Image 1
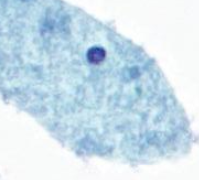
Cervical cytology, Papanicolaou stain.
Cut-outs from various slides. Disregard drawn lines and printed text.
Interpretation: Gardnerella vaginalis.
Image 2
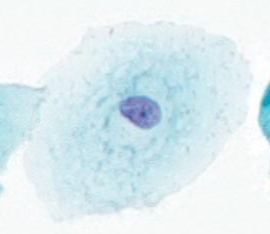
Seen here: intermediate squamous cell(s) (category: normal cellular component).
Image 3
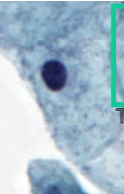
The finding here is superficial squamous cell(s).
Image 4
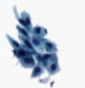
Seen here: squamous metaplasia (category: non-neoplastic finding).
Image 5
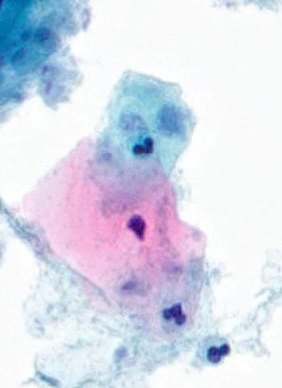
Read as Trichomonas vaginalis.
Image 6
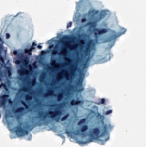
Intermediate squamous cell(s).